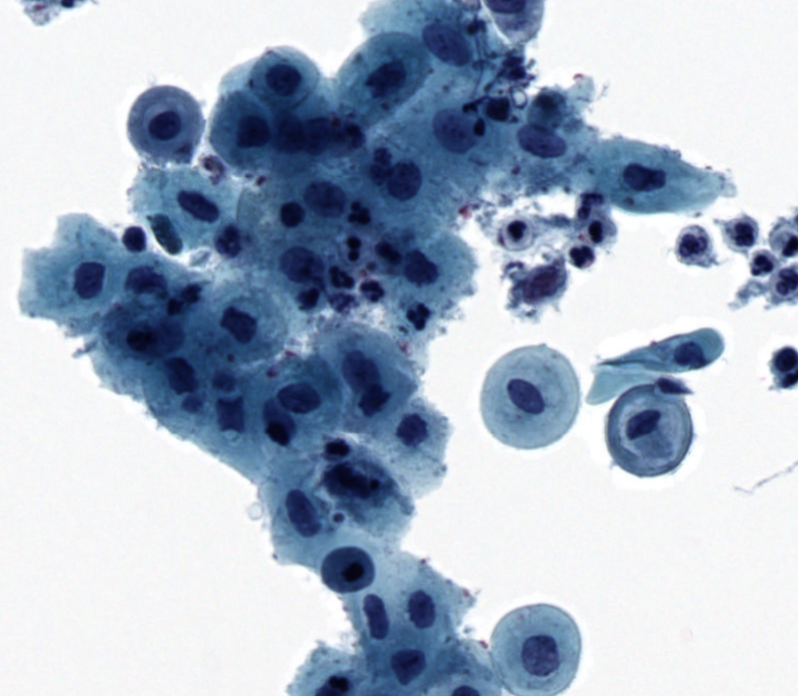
Pap test, light microscopy.
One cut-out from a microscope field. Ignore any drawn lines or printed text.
Interpretation: squamous metaplasia.